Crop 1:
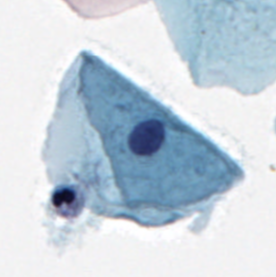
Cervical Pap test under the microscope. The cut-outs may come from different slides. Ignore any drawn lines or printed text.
This shows intermediate squamous cell(s).
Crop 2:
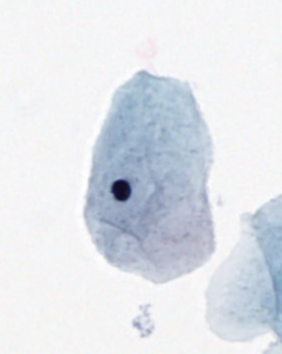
Superficial squamous cell(s). Category: normal cellular component.